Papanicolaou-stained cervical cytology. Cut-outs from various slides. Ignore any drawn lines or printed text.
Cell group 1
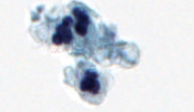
Finding: neutrophil(s)
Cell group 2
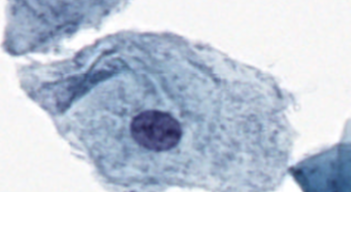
Finding: intermediate squamous cell(s)
Category: normal cellular component
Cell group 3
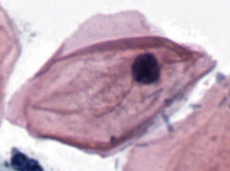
Finding: superficial squamous cell(s)
Category: normal cellular component
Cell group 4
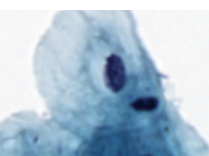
Finding: intermediate squamous cell(s)
Category: normal cellular component
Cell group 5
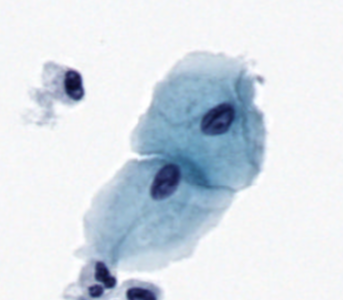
Finding: intermediate squamous cell(s)
Category: normal cellular component
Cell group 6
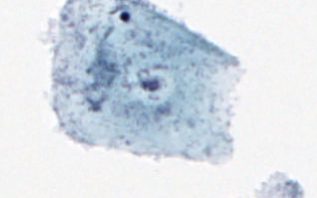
Finding: squamous cell(s) with a perinuclear halo